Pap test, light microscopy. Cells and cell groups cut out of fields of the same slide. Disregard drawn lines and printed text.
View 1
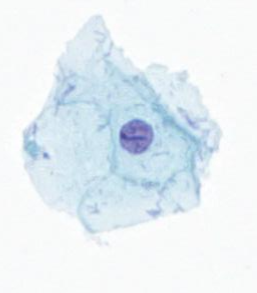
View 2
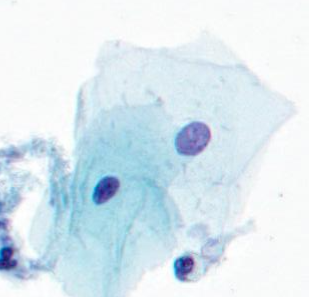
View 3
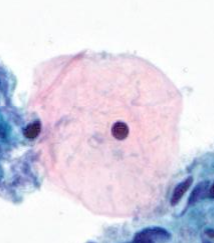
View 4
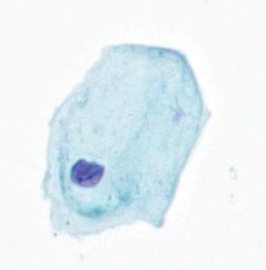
{"view_1": "intermediate squamous cell(s)", "view_2": "intermediate squamous cell(s)", "view_3": "superficial squamous cell(s)", "view_4": "intermediate squamous cell(s)"}